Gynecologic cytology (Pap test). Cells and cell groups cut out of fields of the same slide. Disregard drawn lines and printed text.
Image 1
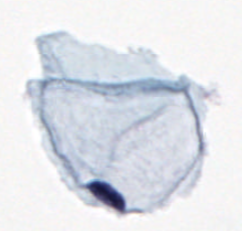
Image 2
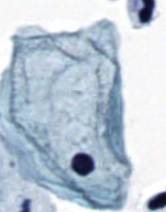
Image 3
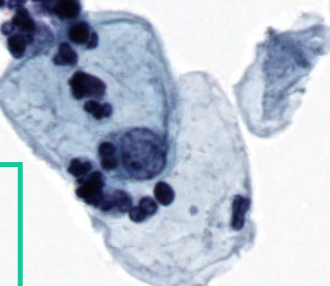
Image 1: superficial squamous cell(s)
Image 2: superficial squamous cell(s)
Image 3: intermediate squamous cell(s)